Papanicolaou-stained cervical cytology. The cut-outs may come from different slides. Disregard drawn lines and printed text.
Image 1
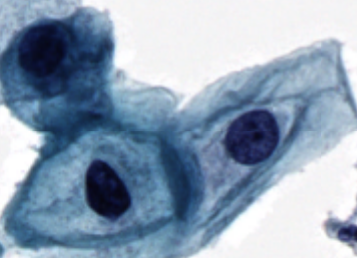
Finding: ASC-US
Category: epithelial cell abnormality, squamous
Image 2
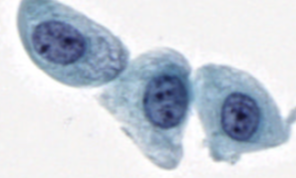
Finding: squamous metaplasia
Category: non-neoplastic finding
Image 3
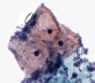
Finding: superficial squamous cell(s)
Category: normal cellular component
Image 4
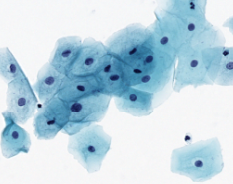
Finding: intermediate squamous cell(s)
Category: normal cellular component
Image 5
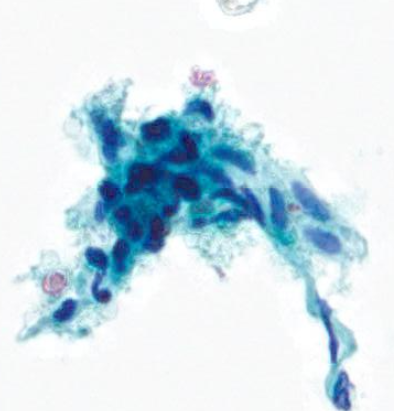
Finding: squamous metaplasia
Category: non-neoplastic finding